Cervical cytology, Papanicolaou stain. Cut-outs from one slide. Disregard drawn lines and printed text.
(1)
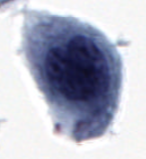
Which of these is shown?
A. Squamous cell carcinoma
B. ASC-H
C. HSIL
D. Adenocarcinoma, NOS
C. HSIL
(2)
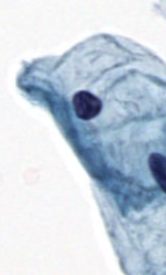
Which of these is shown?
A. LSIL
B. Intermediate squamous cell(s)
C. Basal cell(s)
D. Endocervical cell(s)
B. Intermediate squamous cell(s)
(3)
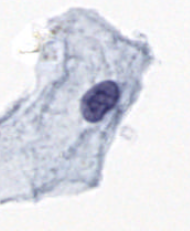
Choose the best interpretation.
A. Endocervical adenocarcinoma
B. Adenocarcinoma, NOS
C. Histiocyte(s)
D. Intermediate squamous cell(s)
D. Intermediate squamous cell(s)